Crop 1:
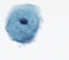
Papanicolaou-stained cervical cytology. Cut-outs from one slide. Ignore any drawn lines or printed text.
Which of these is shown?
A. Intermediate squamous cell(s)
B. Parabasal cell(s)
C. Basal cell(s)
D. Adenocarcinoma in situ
A. Intermediate squamous cell(s)
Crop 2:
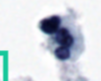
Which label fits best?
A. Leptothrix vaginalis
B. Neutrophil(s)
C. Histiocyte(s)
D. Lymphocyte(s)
B. Neutrophil(s)
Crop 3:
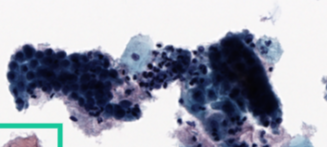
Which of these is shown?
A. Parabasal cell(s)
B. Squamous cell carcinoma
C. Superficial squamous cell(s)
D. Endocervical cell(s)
D. Endocervical cell(s)